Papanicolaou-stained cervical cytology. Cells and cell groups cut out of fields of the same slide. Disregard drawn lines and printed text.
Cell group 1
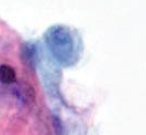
Finding: Trichomonas vaginalis
Category: organism
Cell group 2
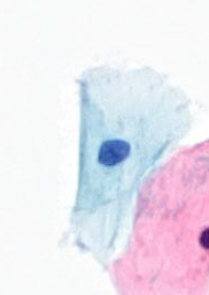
Finding: intermediate squamous cell(s)
Category: normal cellular component
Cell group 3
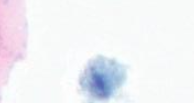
Finding: Trichomonas vaginalis
Category: organism
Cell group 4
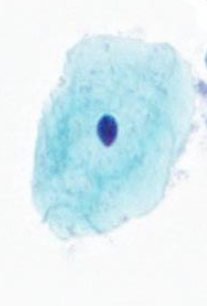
Finding: intermediate squamous cell(s)
Category: normal cellular component